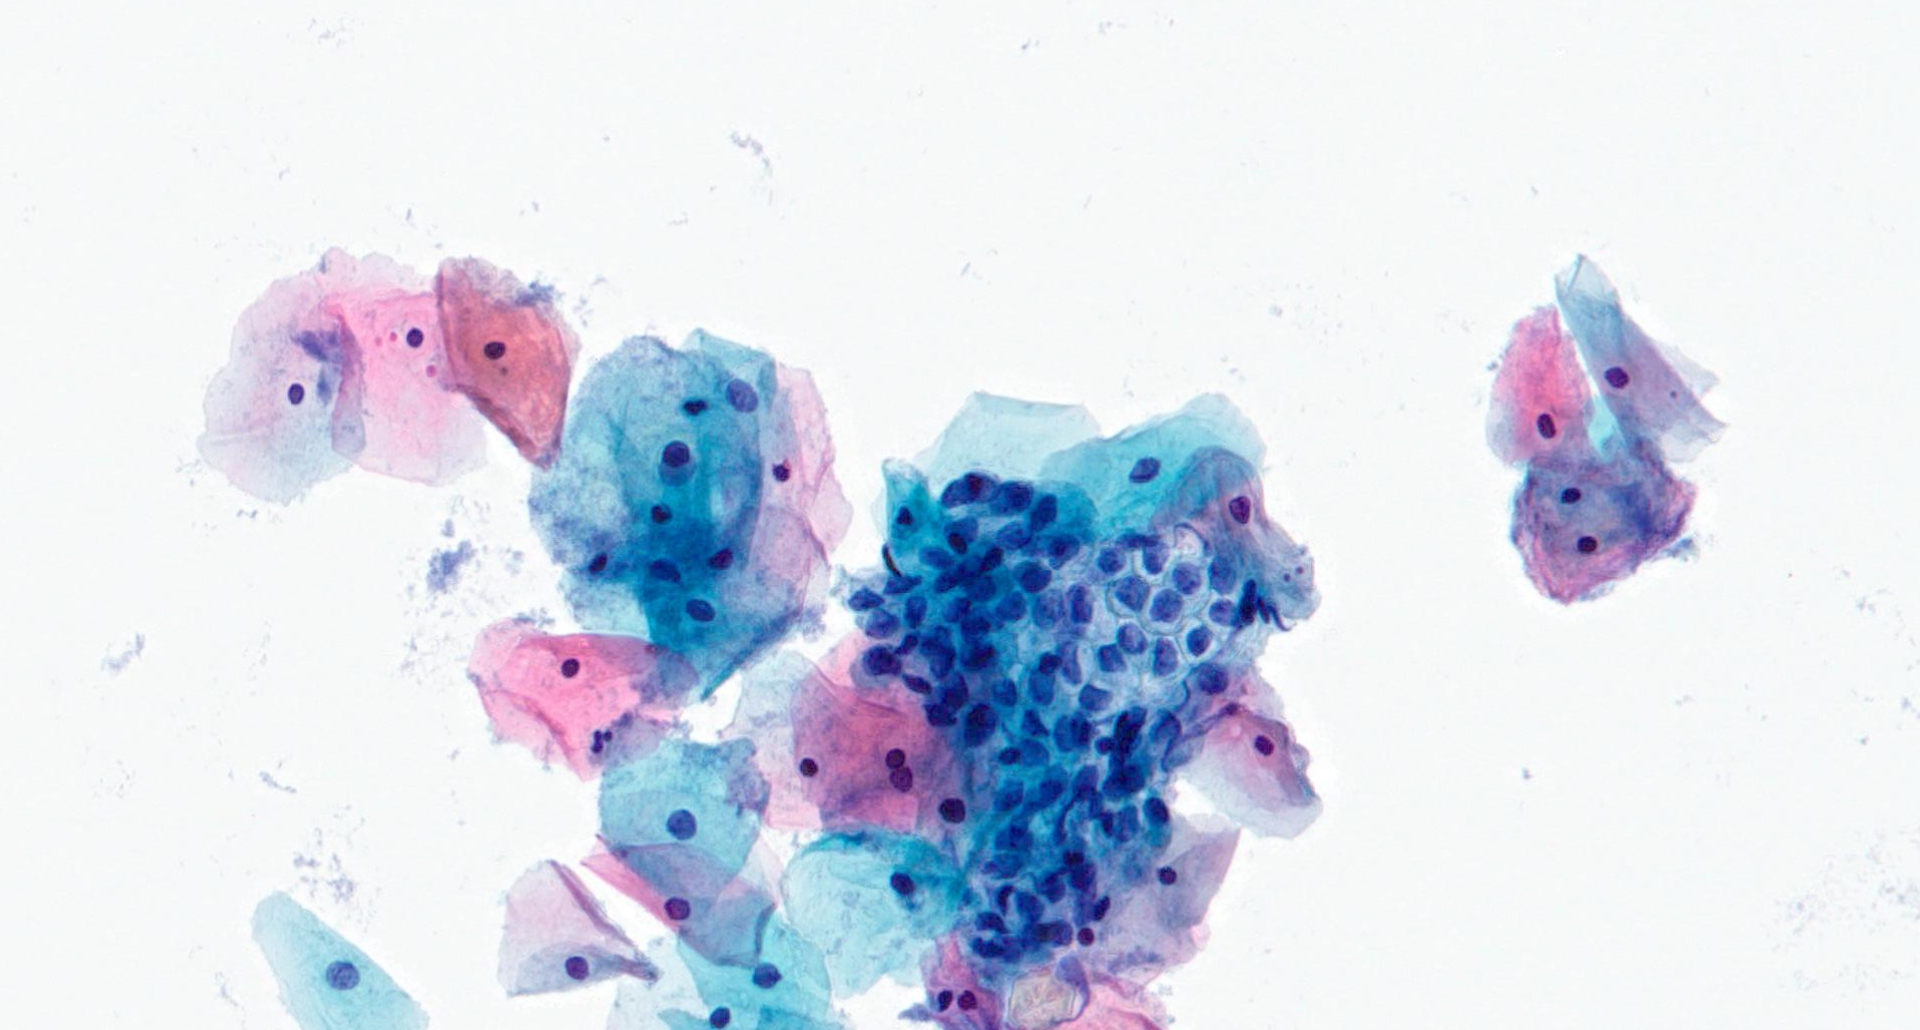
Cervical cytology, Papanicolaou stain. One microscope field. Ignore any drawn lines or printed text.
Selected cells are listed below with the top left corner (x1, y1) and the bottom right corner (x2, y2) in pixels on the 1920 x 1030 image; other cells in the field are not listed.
Superficial squamous cell(s) at x1=165, y1=227, x2=595, y2=516
Endocervical glandular cell(s) at x1=826, y1=435, x2=1284, y2=893
Superficial squamous cell(s) at x1=1446, y1=223, x2=1742, y2=618